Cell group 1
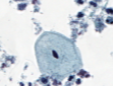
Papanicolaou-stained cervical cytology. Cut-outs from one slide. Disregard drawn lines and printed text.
Intermediate squamous cell(s). Category: normal cellular component.
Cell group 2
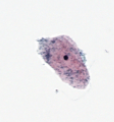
The finding here is superficial squamous cell(s).
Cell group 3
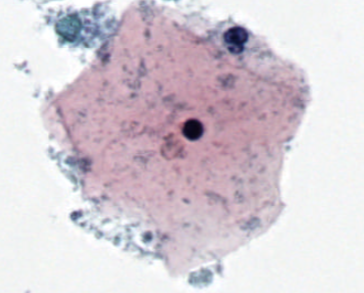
Read as superficial squamous cell(s).
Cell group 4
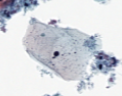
Seen here: superficial squamous cell(s) (category: normal cellular component).